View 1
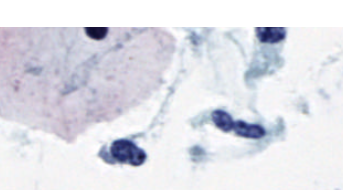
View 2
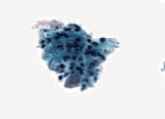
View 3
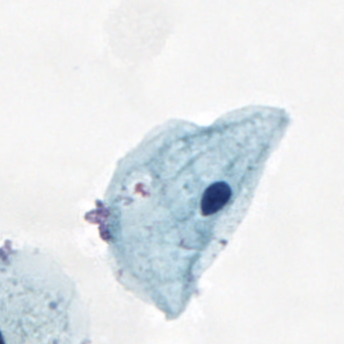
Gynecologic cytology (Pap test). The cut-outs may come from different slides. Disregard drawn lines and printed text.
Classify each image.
View 1: neutrophil(s)
View 2: neutrophil(s)
View 3: intermediate squamous cell(s)